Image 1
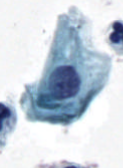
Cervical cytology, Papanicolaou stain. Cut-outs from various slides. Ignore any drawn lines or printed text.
The finding here is squamous metaplasia.
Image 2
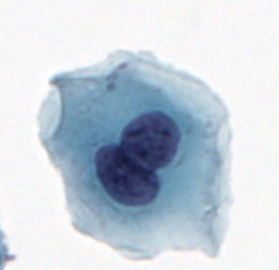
This shows low-grade squamous intraepithelial lesion (LSIL).
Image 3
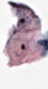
The finding here is superficial squamous cell(s).
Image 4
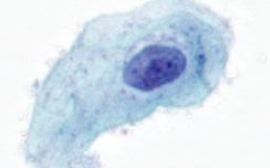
Interpretation: low-grade squamous intraepithelial lesion (LSIL).
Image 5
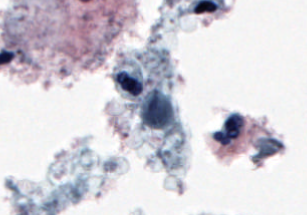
Interpretation: Trichomonas vaginalis.